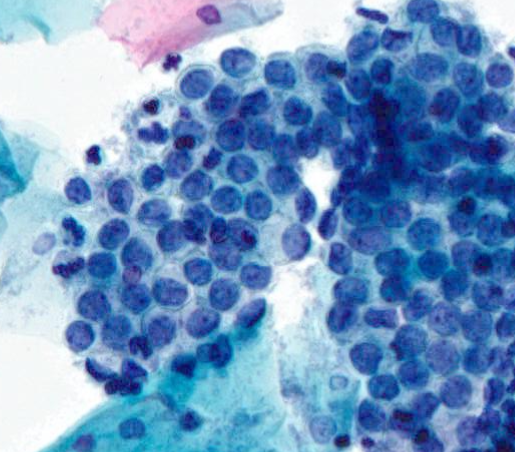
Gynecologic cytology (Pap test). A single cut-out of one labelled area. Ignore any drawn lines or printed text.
{"finding": "endocervical cell(s)", "category": "normal cellular component"}